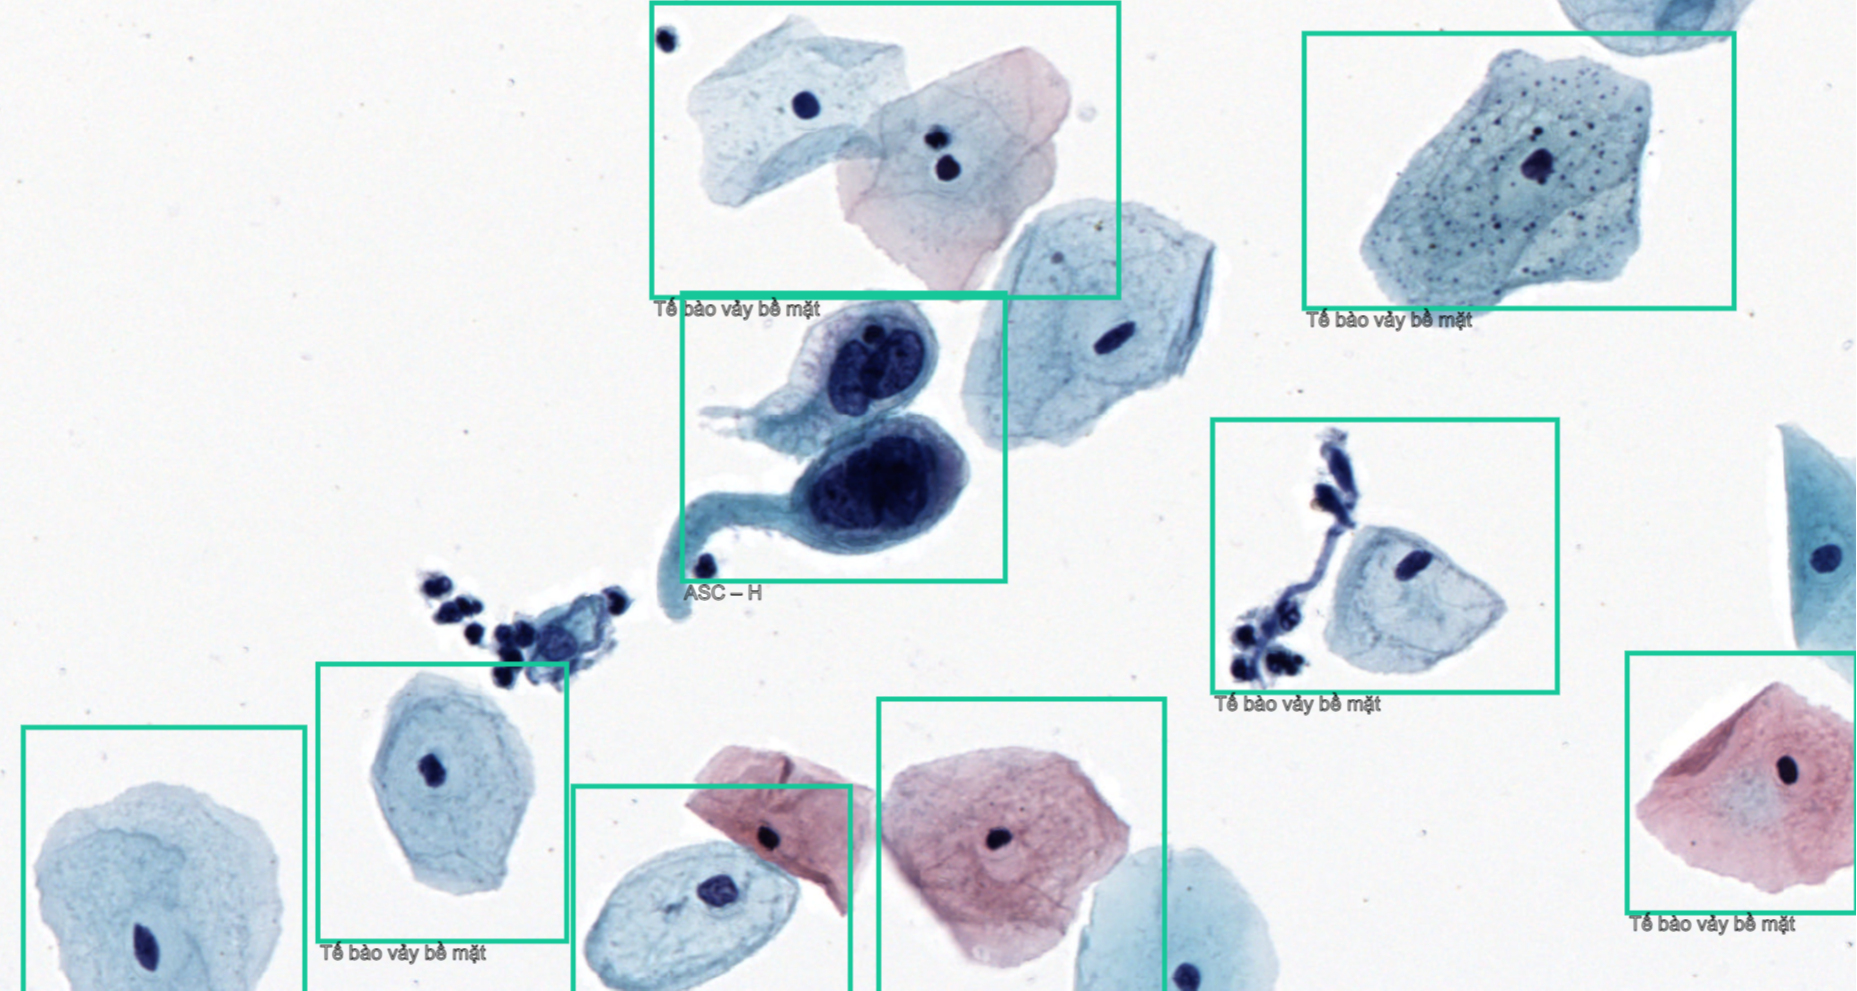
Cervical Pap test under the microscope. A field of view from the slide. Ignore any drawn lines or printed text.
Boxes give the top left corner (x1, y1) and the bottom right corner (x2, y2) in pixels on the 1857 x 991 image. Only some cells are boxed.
Intermediate squamous cell(s) at x1=24, y1=728, x2=305, y2=991
Intermediate squamous cell(s) at x1=574, y1=787, x2=851, y2=991
HSIL at x1=683, y1=294, x2=1006, y2=582
Intermediate squamous cell(s) at x1=1213, y1=420, x2=1558, y2=693
Superficial squamous cell(s) at x1=1305, y1=34, x2=1735, y2=309